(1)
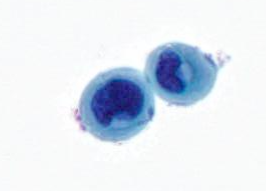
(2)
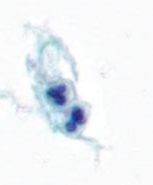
Papanicolaou-stained cervical cytology.
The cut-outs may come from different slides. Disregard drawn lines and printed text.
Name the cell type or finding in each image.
Image 1: atypical squamous cells, cannot exclude HSIL (ASC-H)
Image 2: polymorphonuclear neutrophil(s)